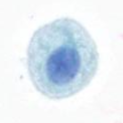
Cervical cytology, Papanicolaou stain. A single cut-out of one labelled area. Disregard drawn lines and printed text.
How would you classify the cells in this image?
The finding here is parabasal cell(s).